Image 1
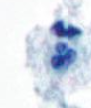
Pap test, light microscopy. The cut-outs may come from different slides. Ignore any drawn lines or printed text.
The finding here is neutrophil(s).
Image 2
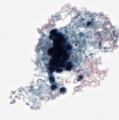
The finding here is endometrial cells.
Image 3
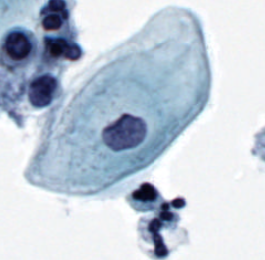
Seen here: intermediate squamous cell(s) (category: normal cellular component).
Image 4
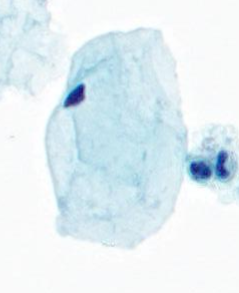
Superficial squamous cell(s).
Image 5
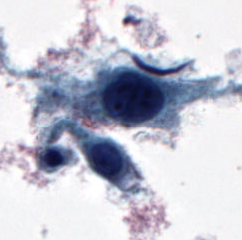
Read as squamous cell carcinoma (SCC).